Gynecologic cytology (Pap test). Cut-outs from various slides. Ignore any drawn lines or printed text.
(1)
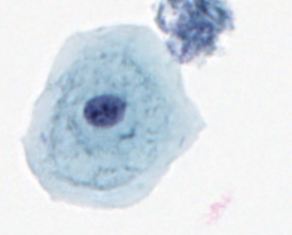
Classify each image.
Intermediate squamous cell(s). Category: normal cellular component.
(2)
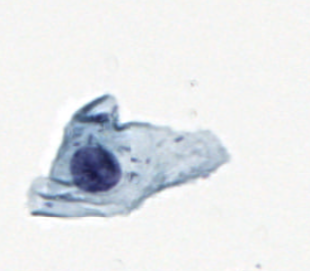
Read as ASC-US.
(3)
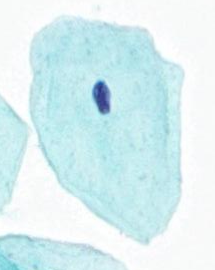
Read as superficial squamous cell(s).
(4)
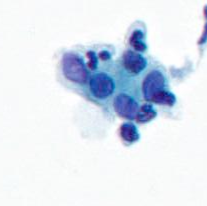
HSIL. Category: epithelial cell abnormality, squamous.
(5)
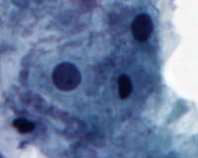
This shows Gardnerella vaginalis.
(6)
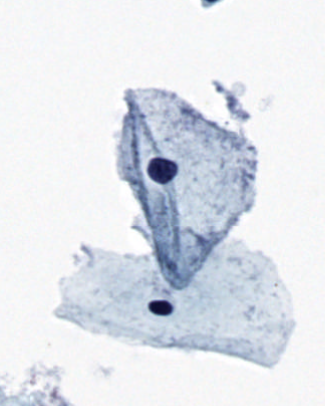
Read as parabasal cell(s).